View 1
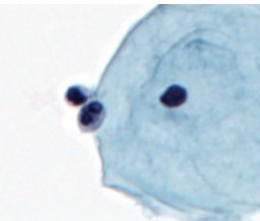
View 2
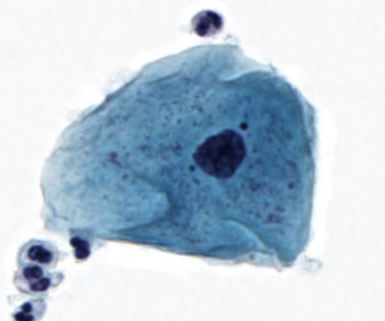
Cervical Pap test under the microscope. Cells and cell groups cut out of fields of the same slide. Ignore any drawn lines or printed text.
View 1: superficial squamous cell(s)
View 2: ASC-US